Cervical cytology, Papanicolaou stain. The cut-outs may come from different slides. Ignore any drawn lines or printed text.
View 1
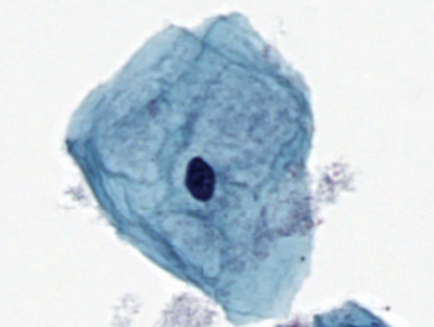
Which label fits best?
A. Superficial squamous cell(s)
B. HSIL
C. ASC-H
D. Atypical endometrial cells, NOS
A. Superficial squamous cell(s)
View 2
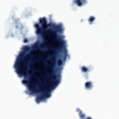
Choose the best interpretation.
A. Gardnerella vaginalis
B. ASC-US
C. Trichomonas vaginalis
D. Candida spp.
A. Gardnerella vaginalis
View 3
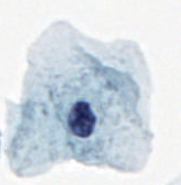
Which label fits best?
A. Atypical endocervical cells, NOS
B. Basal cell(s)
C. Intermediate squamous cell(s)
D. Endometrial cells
C. Intermediate squamous cell(s)